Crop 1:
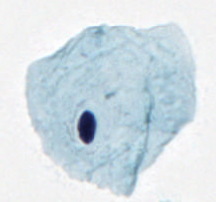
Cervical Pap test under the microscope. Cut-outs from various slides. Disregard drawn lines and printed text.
Superficial squamous cell(s). Category: normal cellular component.
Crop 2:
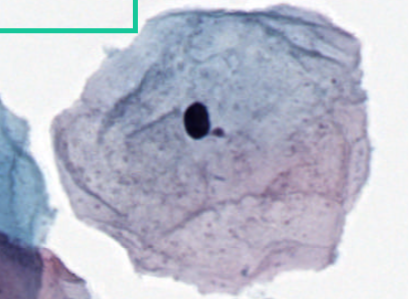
Superficial squamous cell(s). Category: normal cellular component.
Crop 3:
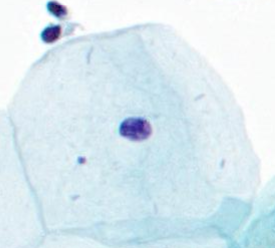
Read as intermediate squamous cell(s).
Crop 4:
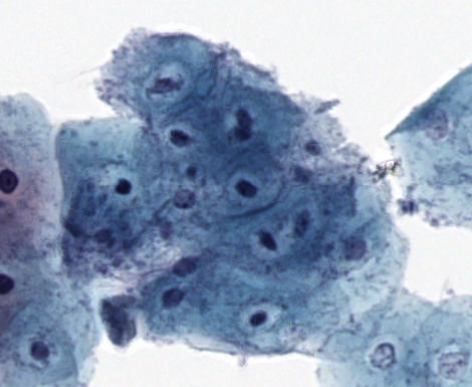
Interpretation: squamous cell(s) with a perinuclear halo.
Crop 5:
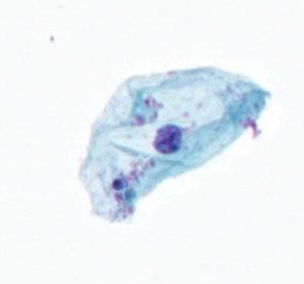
Intermediate squamous cell(s).
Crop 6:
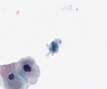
Trichomonas vaginalis.